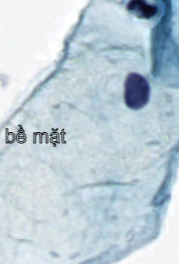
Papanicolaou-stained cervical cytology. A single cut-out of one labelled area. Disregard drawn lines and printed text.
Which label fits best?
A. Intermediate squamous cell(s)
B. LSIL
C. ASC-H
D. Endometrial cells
A. Intermediate squamous cell(s)